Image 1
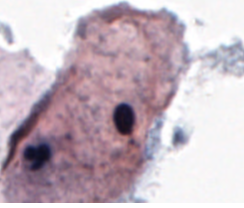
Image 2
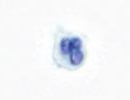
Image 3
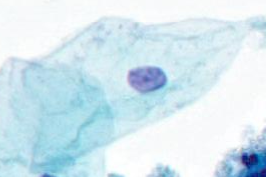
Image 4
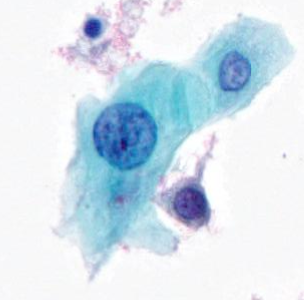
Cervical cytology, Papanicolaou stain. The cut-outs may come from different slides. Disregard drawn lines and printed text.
Image 1: superficial squamous cell(s)
Image 2: polymorphonuclear neutrophil(s)
Image 3: intermediate squamous cell(s)
Image 4: HSIL